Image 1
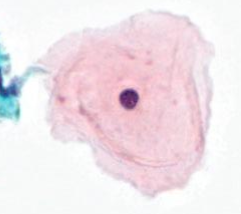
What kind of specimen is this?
Papanicolaou-stained cervical cytology.
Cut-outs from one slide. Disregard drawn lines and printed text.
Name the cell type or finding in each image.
Superficial squamous cell(s).
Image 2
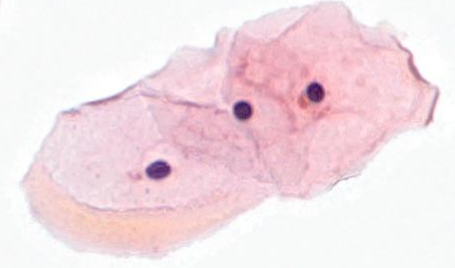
This shows superficial squamous cell(s).
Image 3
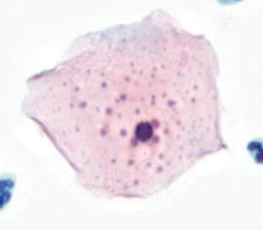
Seen here: superficial squamous cell(s) (category: normal cellular component).
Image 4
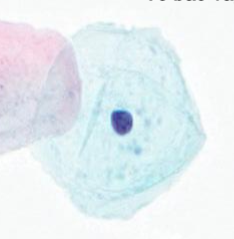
Seen here: superficial squamous cell(s) (category: normal cellular component).
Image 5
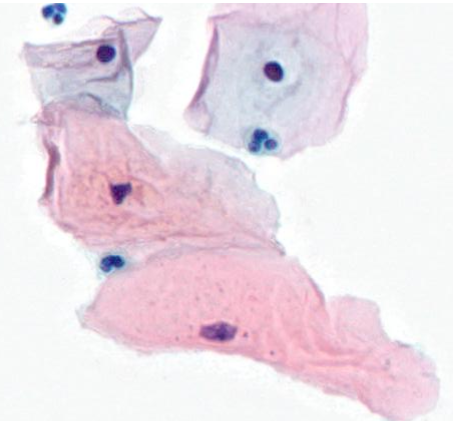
Read as superficial squamous cell(s).
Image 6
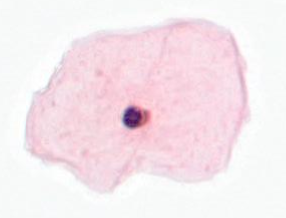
This shows superficial squamous cell(s).
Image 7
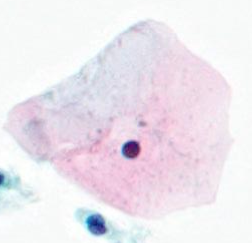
This shows superficial squamous cell(s).
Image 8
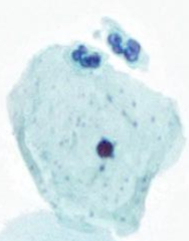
Interpretation: superficial squamous cell(s).